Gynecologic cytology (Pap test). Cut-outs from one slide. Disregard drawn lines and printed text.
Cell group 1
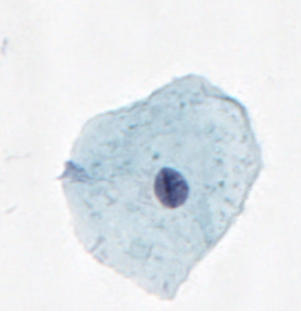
{"finding": "intermediate squamous cell(s)", "category": "normal cellular component"}
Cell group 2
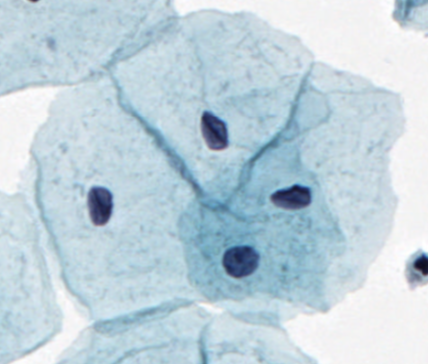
{"finding": "intermediate squamous cell(s)", "category": "normal cellular component"}
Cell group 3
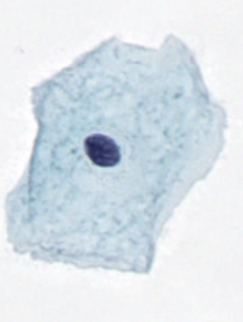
{"finding": "intermediate squamous cell(s)", "category": "normal cellular component"}
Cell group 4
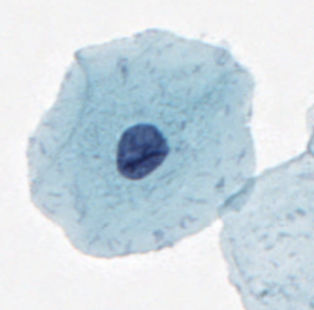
{"finding": "intermediate squamous cell(s)", "category": "normal cellular component"}
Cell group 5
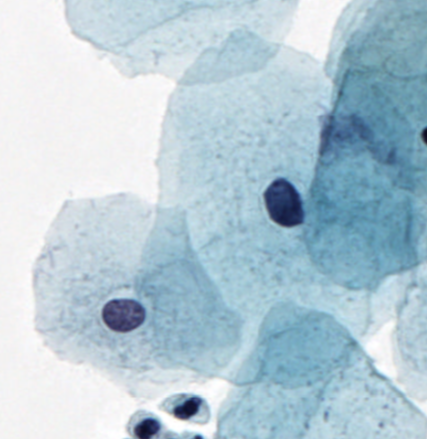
{"finding": "intermediate squamous cell(s)", "category": "normal cellular component"}